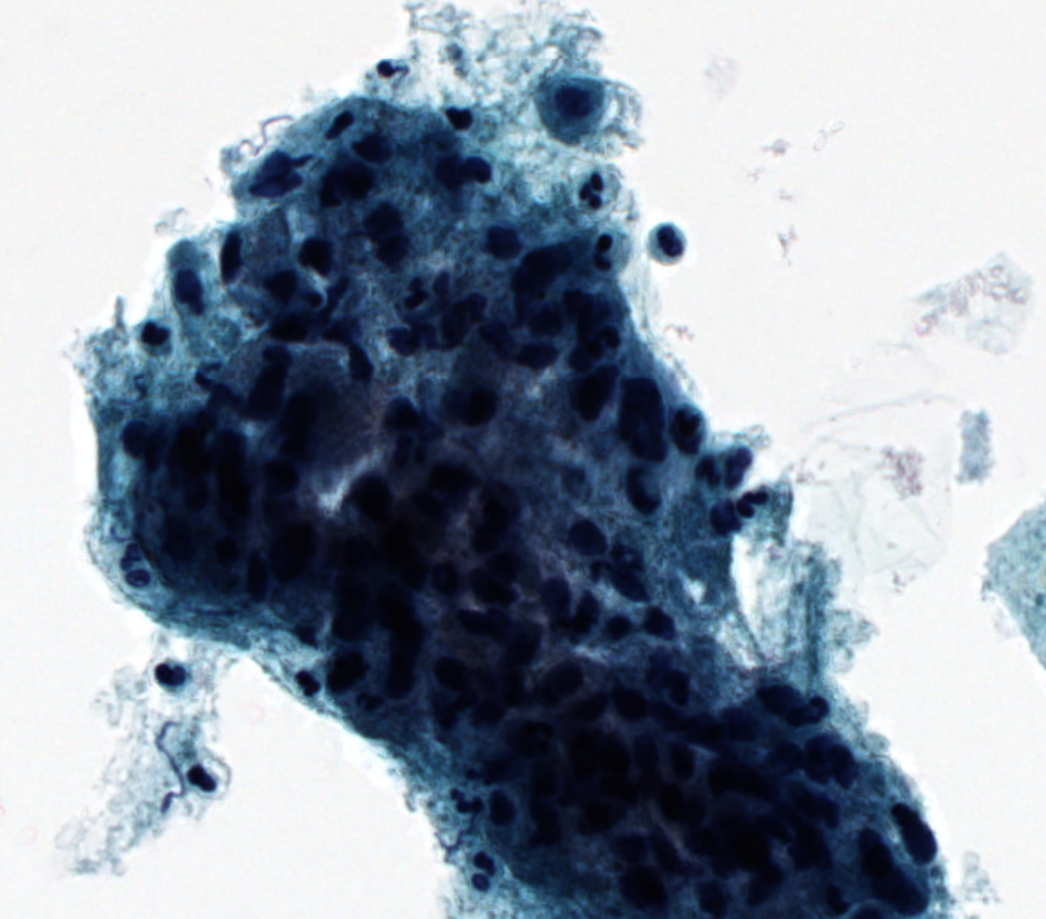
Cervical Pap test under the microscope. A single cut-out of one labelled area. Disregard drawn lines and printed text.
{"finding": "ASC-H", "category": "epithelial cell abnormality, squamous"}